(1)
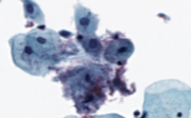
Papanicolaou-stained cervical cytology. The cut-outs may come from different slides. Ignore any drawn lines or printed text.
{"finding": "intermediate squamous cell(s)", "category": "normal cellular component"}
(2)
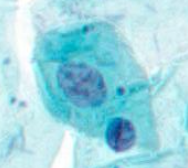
{"finding": "squamous metaplasia", "category": "non-neoplastic finding"}
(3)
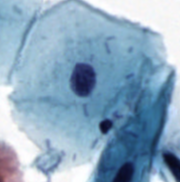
{"finding": "intermediate squamous cell(s)", "category": "normal cellular component"}
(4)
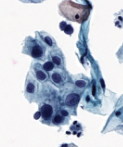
{"finding": "LSIL", "category": "epithelial cell abnormality, squamous"}
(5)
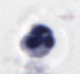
{"finding": "neutrophil(s)"}